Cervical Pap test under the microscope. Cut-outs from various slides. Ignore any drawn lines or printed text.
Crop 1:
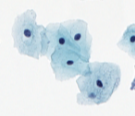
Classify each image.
This shows intermediate squamous cell(s).
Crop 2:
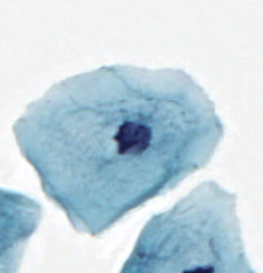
This shows intermediate squamous cell(s).
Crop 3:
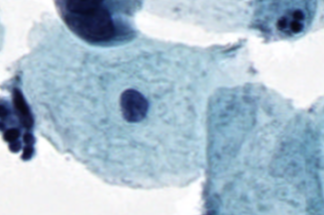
This shows intermediate squamous cell(s).
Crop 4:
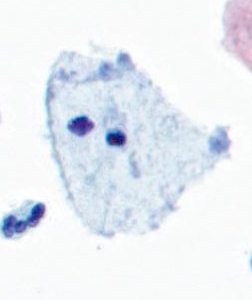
Seen here: superficial squamous cell(s) (category: normal cellular component).